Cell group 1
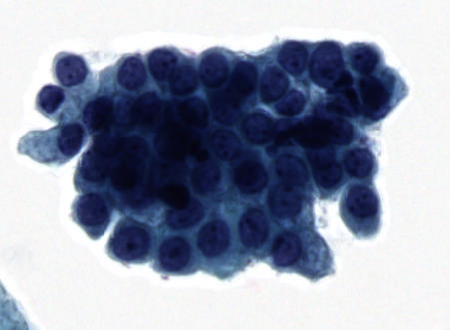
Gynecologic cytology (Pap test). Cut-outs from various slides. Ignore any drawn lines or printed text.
Seen here: endocervical glandular cell(s) (category: normal cellular component).
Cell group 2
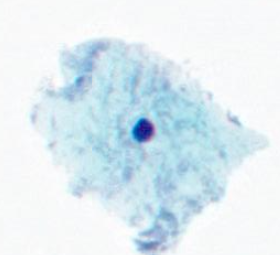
Superficial squamous cell(s).
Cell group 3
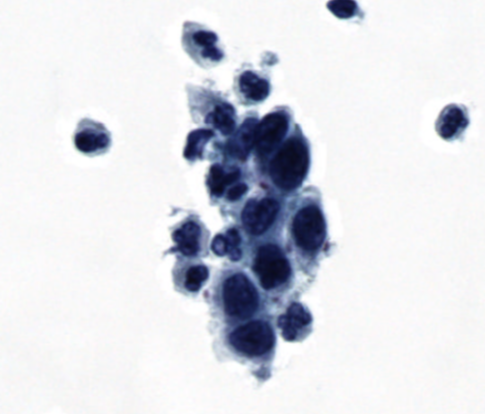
Seen here: high-grade squamous intraepithelial lesion (HSIL) (category: epithelial cell abnormality, squamous).
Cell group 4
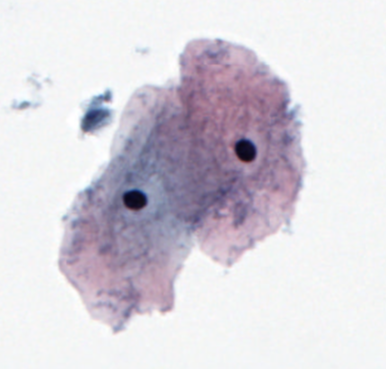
Superficial squamous cell(s). Category: normal cellular component.